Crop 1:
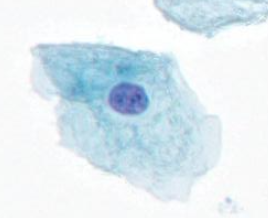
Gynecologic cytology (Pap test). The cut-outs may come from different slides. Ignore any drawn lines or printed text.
Finding: ASC-US
Category: epithelial cell abnormality, squamous
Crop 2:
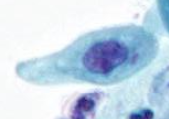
Finding: squamous metaplasia
Category: non-neoplastic finding